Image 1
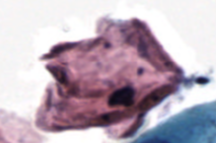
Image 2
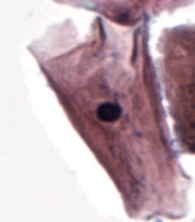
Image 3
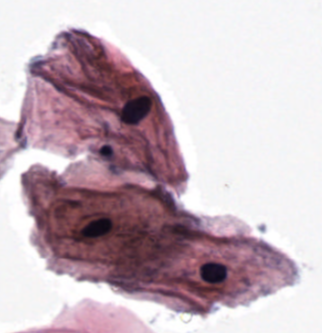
Pap test, light microscopy.
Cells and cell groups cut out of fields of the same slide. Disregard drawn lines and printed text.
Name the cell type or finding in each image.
Image 1: superficial squamous cell(s)
Image 2: superficial squamous cell(s)
Image 3: superficial squamous cell(s)